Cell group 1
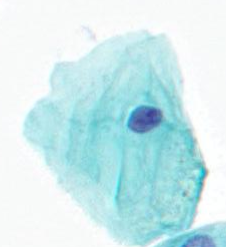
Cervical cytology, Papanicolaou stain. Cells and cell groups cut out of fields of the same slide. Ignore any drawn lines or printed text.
{"finding": "intermediate squamous cell(s)", "category": "normal cellular component"}
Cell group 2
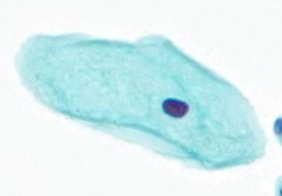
{"finding": "superficial squamous cell(s)", "category": "normal cellular component"}
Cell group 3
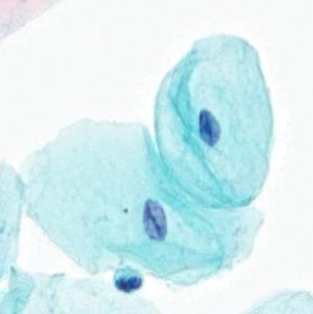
{"finding": "intermediate squamous cell(s)", "category": "normal cellular component"}
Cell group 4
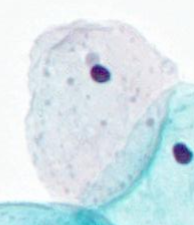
{"finding": "superficial squamous cell(s)", "category": "normal cellular component"}
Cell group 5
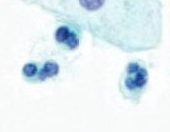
{"finding": "neutrophil(s)"}
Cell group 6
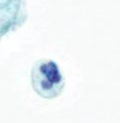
{"finding": "neutrophil(s)"}